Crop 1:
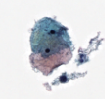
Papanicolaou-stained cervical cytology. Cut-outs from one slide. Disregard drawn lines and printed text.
The finding here is Gardnerella vaginalis (shift in flora suggestive of bacterial vaginosis).
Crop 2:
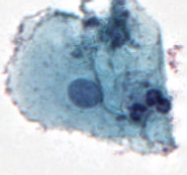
Interpretation: intermediate squamous cell(s).
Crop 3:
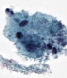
Seen here: Gardnerella vaginalis (shift in flora suggestive of bacterial vaginosis) (category: organism).
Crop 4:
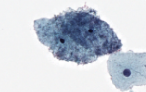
Gardnerella vaginalis (shift in flora suggestive of bacterial vaginosis). Category: organism.
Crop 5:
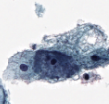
This shows Gardnerella vaginalis (shift in flora suggestive of bacterial vaginosis).
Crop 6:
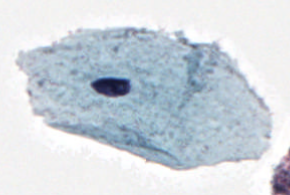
Seen here: superficial squamous cell(s) (category: normal cellular component).